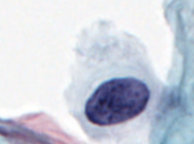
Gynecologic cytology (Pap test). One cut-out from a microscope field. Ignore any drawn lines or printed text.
Finding: HSIL
Category: epithelial cell abnormality, squamous